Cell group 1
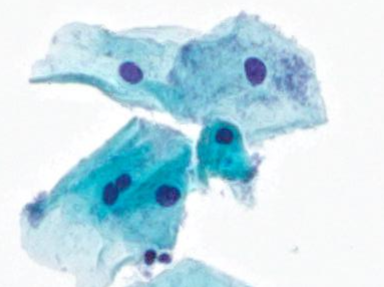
Cervical cytology, Papanicolaou stain.
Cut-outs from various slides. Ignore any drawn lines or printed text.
Finding: intermediate squamous cell(s)
Category: normal cellular component
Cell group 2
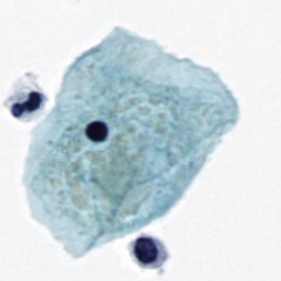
Finding: superficial squamous cell(s)
Category: normal cellular component
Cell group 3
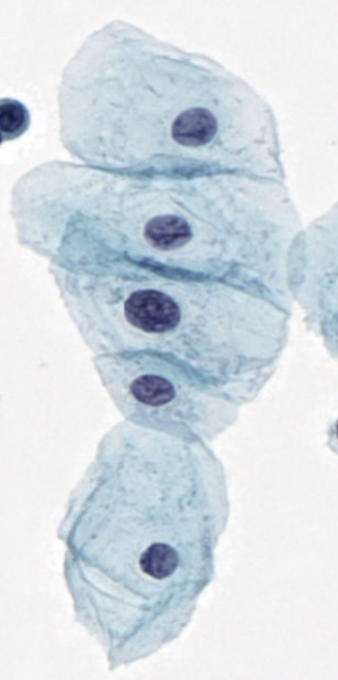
Finding: intermediate squamous cell(s)
Category: normal cellular component
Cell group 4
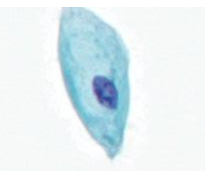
Finding: intermediate squamous cell(s)
Category: normal cellular component
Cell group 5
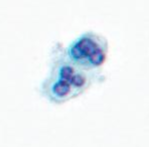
Finding: neutrophil(s)
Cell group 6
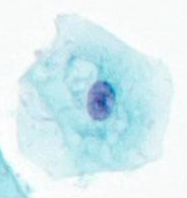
Finding: intermediate squamous cell(s)
Category: normal cellular component
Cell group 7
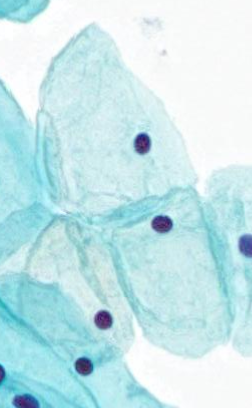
Finding: superficial squamous cell(s)
Category: normal cellular component
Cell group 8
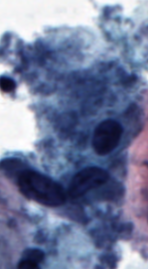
Finding: shift in flora suggestive of bacterial vaginosis
Category: organism